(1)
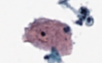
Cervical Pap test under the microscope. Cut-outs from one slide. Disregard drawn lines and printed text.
Finding: superficial squamous cell(s)
Category: normal cellular component
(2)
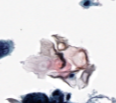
Finding: superficial squamous cell(s)
Category: normal cellular component